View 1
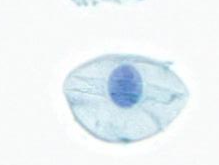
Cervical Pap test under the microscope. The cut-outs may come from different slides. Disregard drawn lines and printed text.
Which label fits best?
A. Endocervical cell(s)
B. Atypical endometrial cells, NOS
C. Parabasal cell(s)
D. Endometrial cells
C. Parabasal cell(s)
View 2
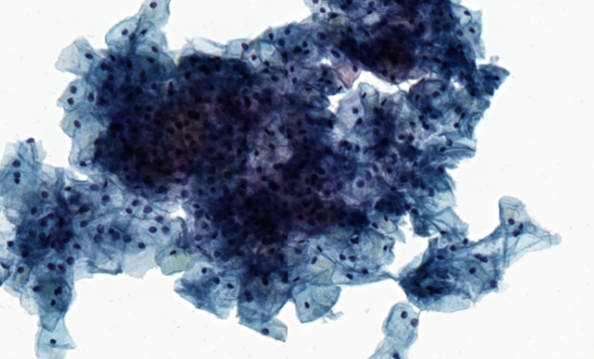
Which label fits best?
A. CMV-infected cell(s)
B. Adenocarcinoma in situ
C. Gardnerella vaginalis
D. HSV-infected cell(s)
C. Gardnerella vaginalis
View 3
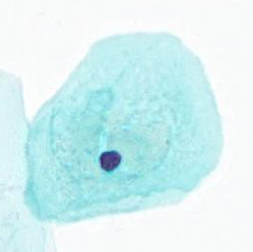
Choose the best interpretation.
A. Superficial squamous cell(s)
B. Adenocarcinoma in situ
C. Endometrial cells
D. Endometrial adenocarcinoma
A. Superficial squamous cell(s)